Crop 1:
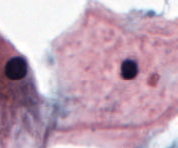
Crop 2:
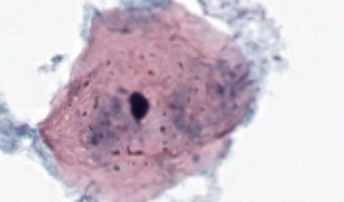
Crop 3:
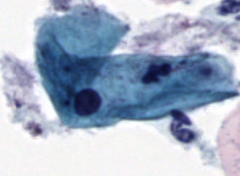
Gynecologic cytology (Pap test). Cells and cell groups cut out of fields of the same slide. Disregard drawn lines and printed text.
{"crop_1": "superficial squamous cell(s)", "crop_2": "superficial squamous cell(s)", "crop_3": "intermediate squamous cell(s)"}